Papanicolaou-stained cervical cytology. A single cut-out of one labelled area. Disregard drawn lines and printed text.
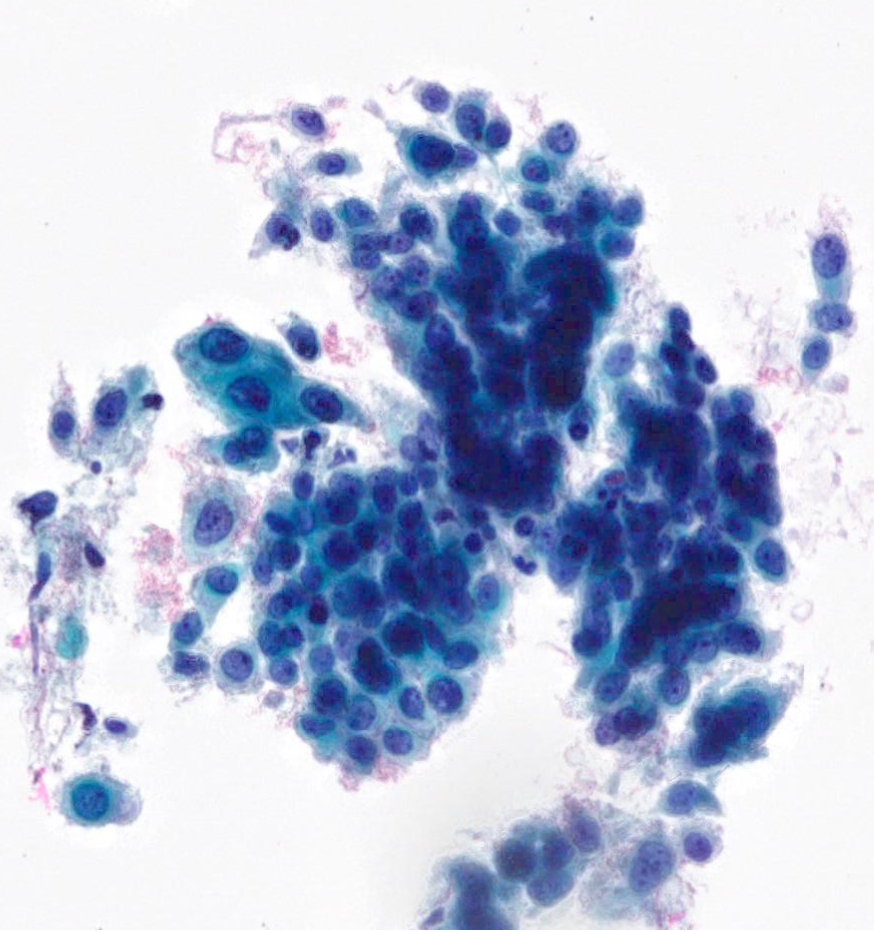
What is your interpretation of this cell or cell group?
High-grade squamous intraepithelial lesion (HSIL).